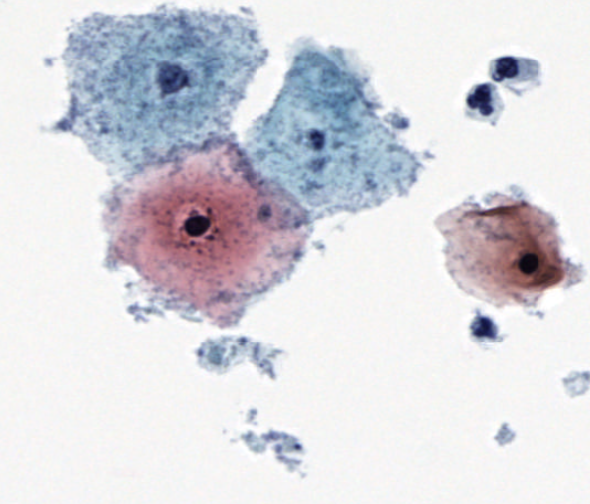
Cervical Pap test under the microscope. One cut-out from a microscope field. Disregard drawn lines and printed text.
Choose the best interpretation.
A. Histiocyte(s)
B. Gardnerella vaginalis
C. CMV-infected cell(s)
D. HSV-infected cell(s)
B. Gardnerella vaginalis